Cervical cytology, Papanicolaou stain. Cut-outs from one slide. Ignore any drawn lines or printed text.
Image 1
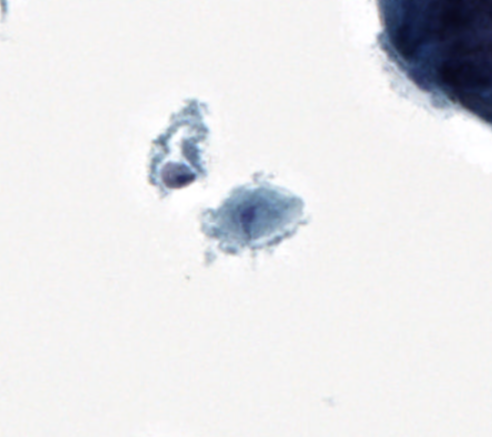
Seen here: Trichomonas vaginalis (category: organism).
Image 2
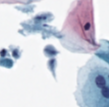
Read as Trichomonas vaginalis.
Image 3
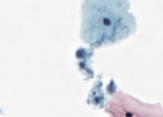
Trichomonas vaginalis.